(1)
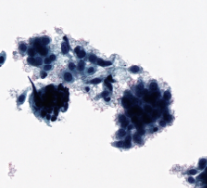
Papanicolaou-stained cervical cytology.
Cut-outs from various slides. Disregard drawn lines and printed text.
{"finding": "squamous cell carcinoma", "category": "epithelial cell abnormality, squamous"}
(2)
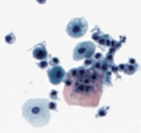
{"finding": "squamous metaplasia", "category": "non-neoplastic finding"}
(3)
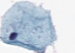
{"finding": "intermediate squamous cell(s)", "category": "normal cellular component"}
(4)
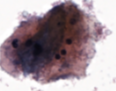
{"finding": "Gardnerella vaginalis", "category": "organism"}
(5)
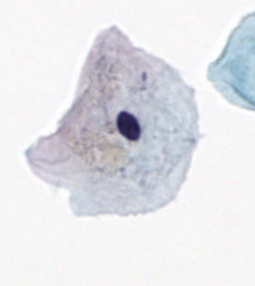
{"finding": "superficial squamous cell(s)", "category": "normal cellular component"}
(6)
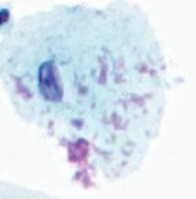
{"finding": "Gardnerella vaginalis", "category": "organism"}
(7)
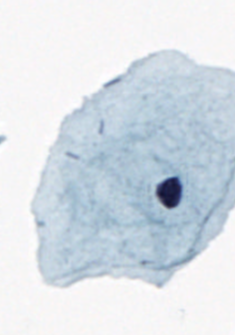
{"finding": "superficial squamous cell(s)", "category": "normal cellular component"}
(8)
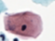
{"finding": "superficial squamous cell(s)", "category": "normal cellular component"}